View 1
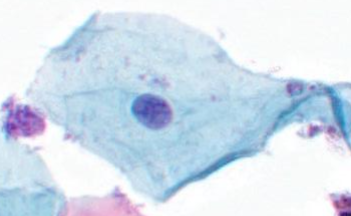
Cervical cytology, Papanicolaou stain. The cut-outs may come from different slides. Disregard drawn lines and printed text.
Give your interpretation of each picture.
Intermediate squamous cell(s). Category: normal cellular component.
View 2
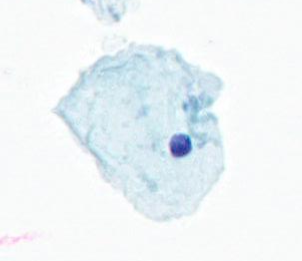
Seen here: superficial squamous cell(s) (category: normal cellular component).
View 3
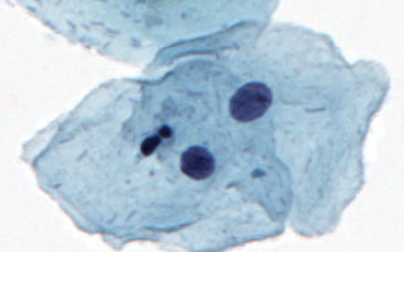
Intermediate squamous cell(s).
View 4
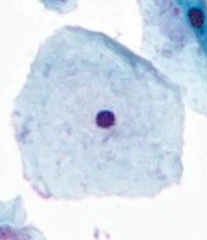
The finding here is superficial squamous cell(s).
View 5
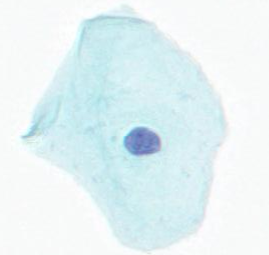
This shows intermediate squamous cell(s).
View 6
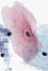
Squamous cell(s) with repair.
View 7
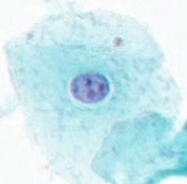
Seen here: intermediate squamous cell(s) (category: normal cellular component).
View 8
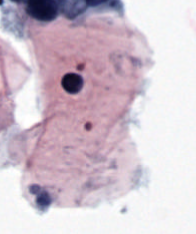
The finding here is superficial squamous cell(s).